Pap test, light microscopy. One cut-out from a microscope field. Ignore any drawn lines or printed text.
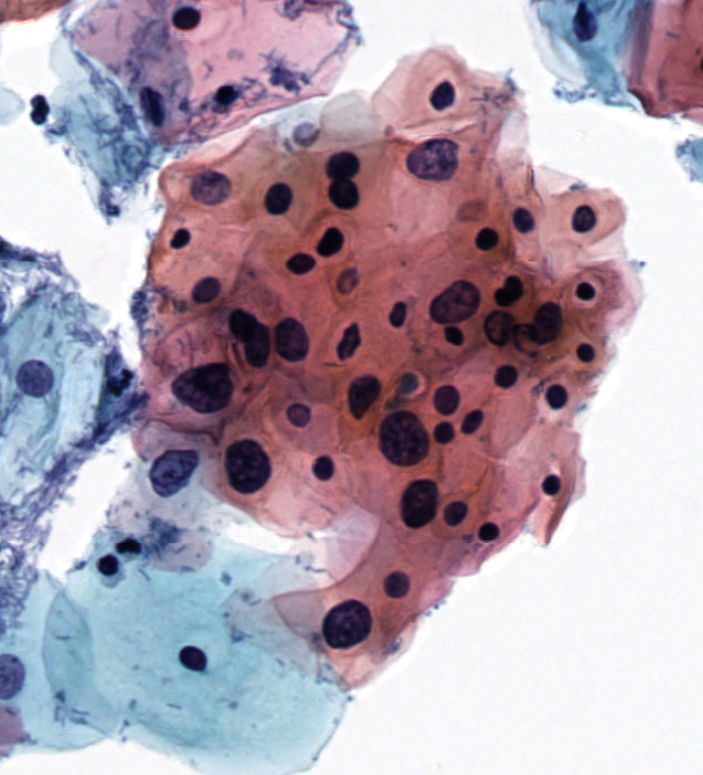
Finding: LSIL
Category: epithelial cell abnormality, squamous